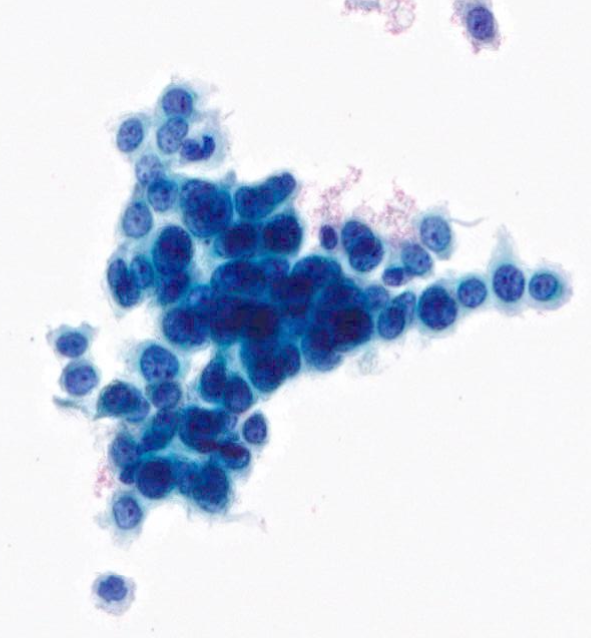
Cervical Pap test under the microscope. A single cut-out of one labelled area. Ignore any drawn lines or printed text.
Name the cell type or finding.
The finding here is high-grade squamous intraepithelial lesion (HSIL).